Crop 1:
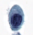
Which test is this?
Cervical cytology, Papanicolaou stain.
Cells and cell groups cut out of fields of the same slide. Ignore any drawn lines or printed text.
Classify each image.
Interpretation: HSIL.
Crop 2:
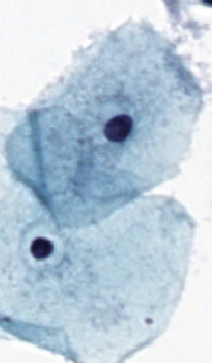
The finding here is shift in flora suggestive of bacterial vaginosis.
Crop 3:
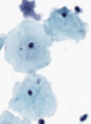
This shows superficial squamous cell(s).
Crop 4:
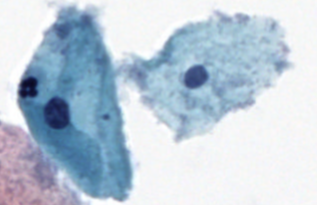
Interpretation: intermediate squamous cell(s).
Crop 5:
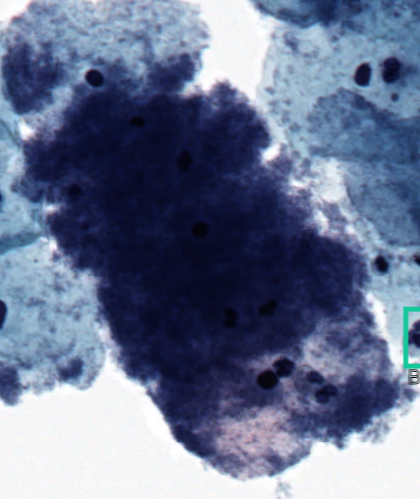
Shift in flora suggestive of bacterial vaginosis.
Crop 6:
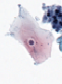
Read as squamous cell(s) with a perinuclear halo.
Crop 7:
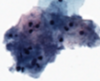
The finding here is shift in flora suggestive of bacterial vaginosis.
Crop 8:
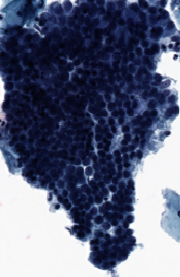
Endocervical cell(s).